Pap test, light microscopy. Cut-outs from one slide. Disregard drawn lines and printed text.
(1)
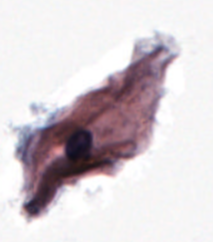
Finding: superficial squamous cell(s)
Category: normal cellular component
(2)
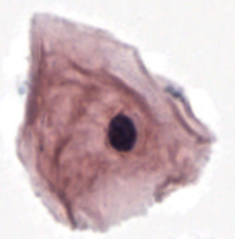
Finding: superficial squamous cell(s)
Category: normal cellular component